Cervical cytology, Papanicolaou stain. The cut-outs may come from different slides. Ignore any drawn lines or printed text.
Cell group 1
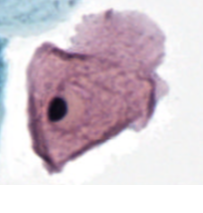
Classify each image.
Superficial squamous cell(s).
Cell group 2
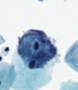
Interpretation: shift in flora suggestive of bacterial vaginosis.
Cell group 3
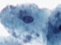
This shows ASC-US.
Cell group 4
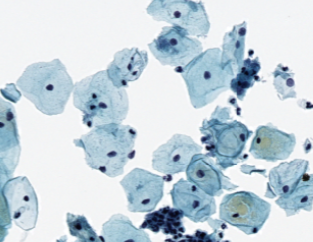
Intermediate squamous cell(s). Category: normal cellular component.